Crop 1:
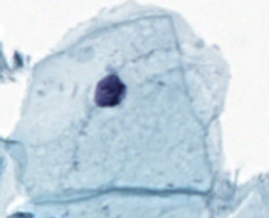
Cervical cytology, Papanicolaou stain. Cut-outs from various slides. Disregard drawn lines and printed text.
Finding: intermediate squamous cell(s)
Category: normal cellular component
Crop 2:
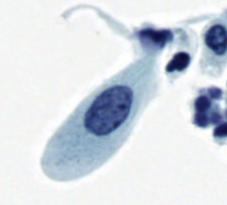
Finding: parabasal cell(s)
Category: normal cellular component
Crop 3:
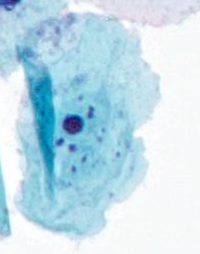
Finding: superficial squamous cell(s)
Category: normal cellular component